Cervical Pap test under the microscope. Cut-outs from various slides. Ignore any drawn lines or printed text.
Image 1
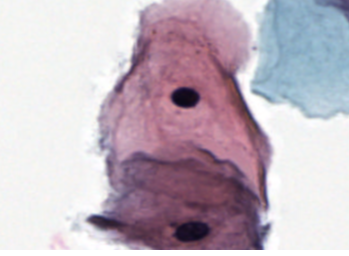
Superficial squamous cell(s).
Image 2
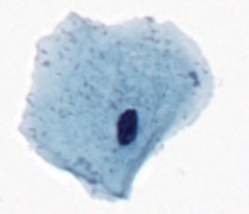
Interpretation: superficial squamous cell(s).
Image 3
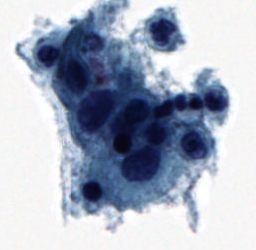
Read as LSIL.
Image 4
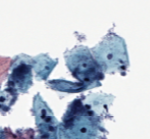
Interpretation: shift in flora suggestive of bacterial vaginosis.